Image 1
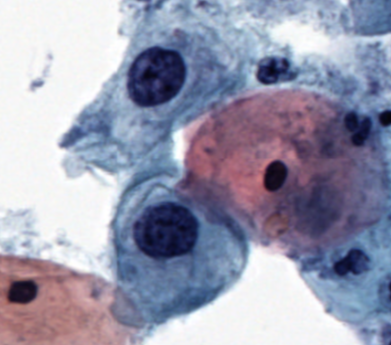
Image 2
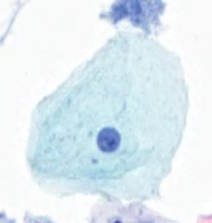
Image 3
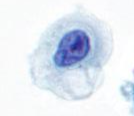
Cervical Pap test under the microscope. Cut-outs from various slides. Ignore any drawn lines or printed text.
Image 1: ASC-US
Image 2: intermediate squamous cell(s)
Image 3: ASC-H